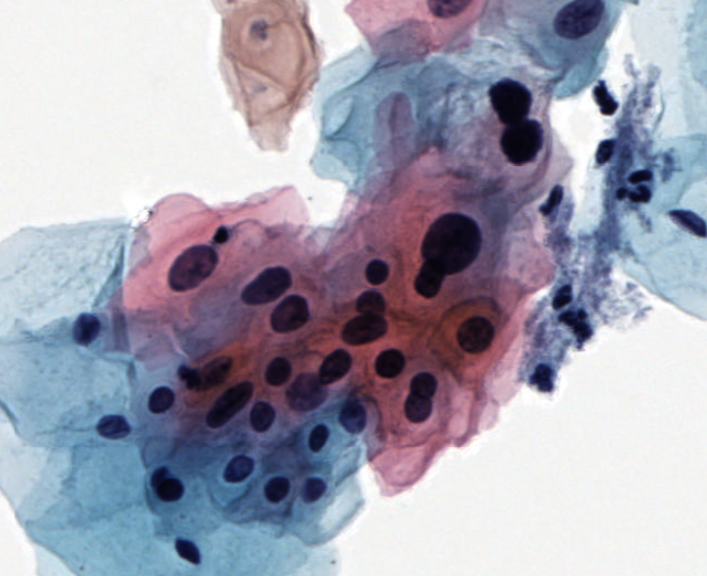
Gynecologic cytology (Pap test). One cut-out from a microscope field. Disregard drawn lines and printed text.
Seen here: low-grade squamous intraepithelial lesion (LSIL) (category: epithelial cell abnormality, squamous).